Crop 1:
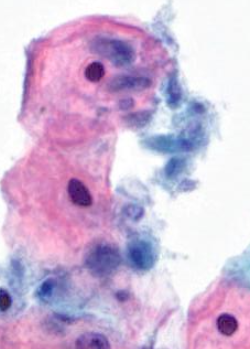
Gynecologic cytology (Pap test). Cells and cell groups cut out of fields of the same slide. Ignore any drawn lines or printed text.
The finding here is Trichomonas vaginalis.
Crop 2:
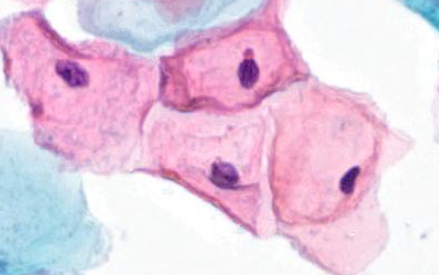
Interpretation: superficial squamous cell(s).
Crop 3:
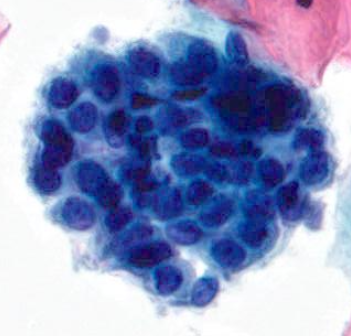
Read as endocervical cell(s).
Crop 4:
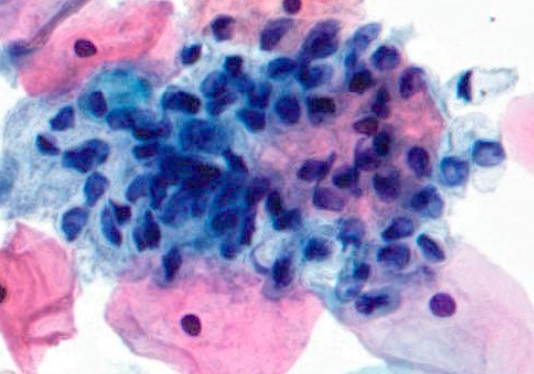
Seen here: endocervical cell(s) (category: normal cellular component).
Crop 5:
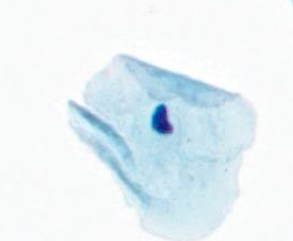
Superficial squamous cell(s).